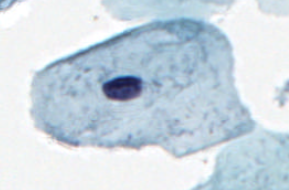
Cervical cytology, Papanicolaou stain.
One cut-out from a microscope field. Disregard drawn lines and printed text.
Intermediate squamous cell(s). Category: normal cellular component.